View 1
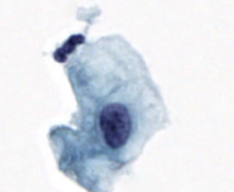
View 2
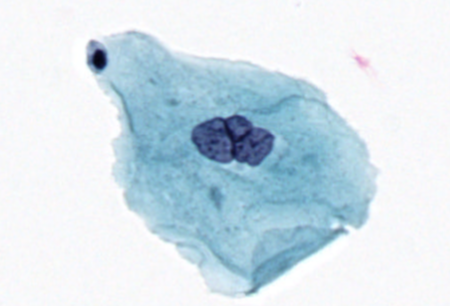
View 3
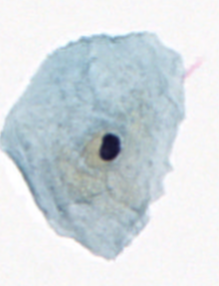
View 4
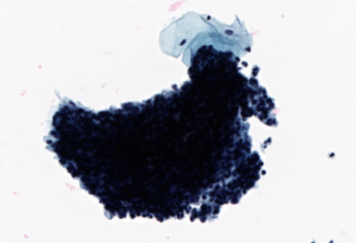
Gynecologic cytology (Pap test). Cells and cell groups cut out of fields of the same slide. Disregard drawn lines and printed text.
View 1: intermediate squamous cell(s)
View 2: atypical squamous cells of undetermined significance (ASC-US)
View 3: superficial squamous cell(s)
View 4: polymorphonuclear neutrophil(s)